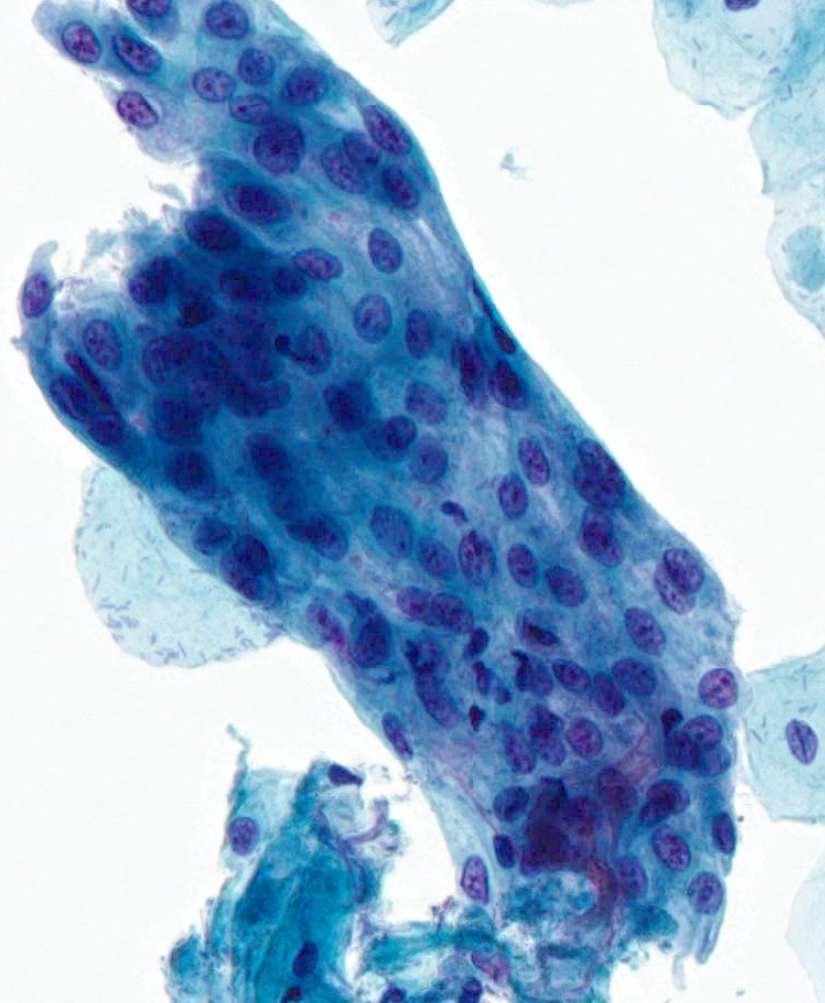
Cervical Pap test under the microscope.
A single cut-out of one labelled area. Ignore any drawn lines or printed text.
Interpretation: squamous metaplasia.